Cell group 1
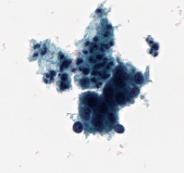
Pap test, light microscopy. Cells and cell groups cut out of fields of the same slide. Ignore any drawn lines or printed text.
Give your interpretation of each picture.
Seen here: high-grade squamous intraepithelial lesion (HSIL) (category: epithelial cell abnormality, squamous).
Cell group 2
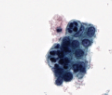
High-grade squamous intraepithelial lesion (HSIL). Category: epithelial cell abnormality, squamous.
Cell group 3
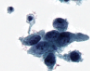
Seen here: high-grade squamous intraepithelial lesion (HSIL) (category: epithelial cell abnormality, squamous).
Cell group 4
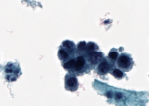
This shows high-grade squamous intraepithelial lesion (HSIL).